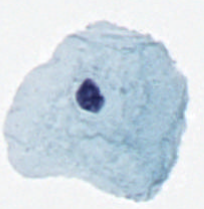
Gynecologic cytology (Pap test).
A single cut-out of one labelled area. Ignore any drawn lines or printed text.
Intermediate squamous cell(s). Category: normal cellular component.